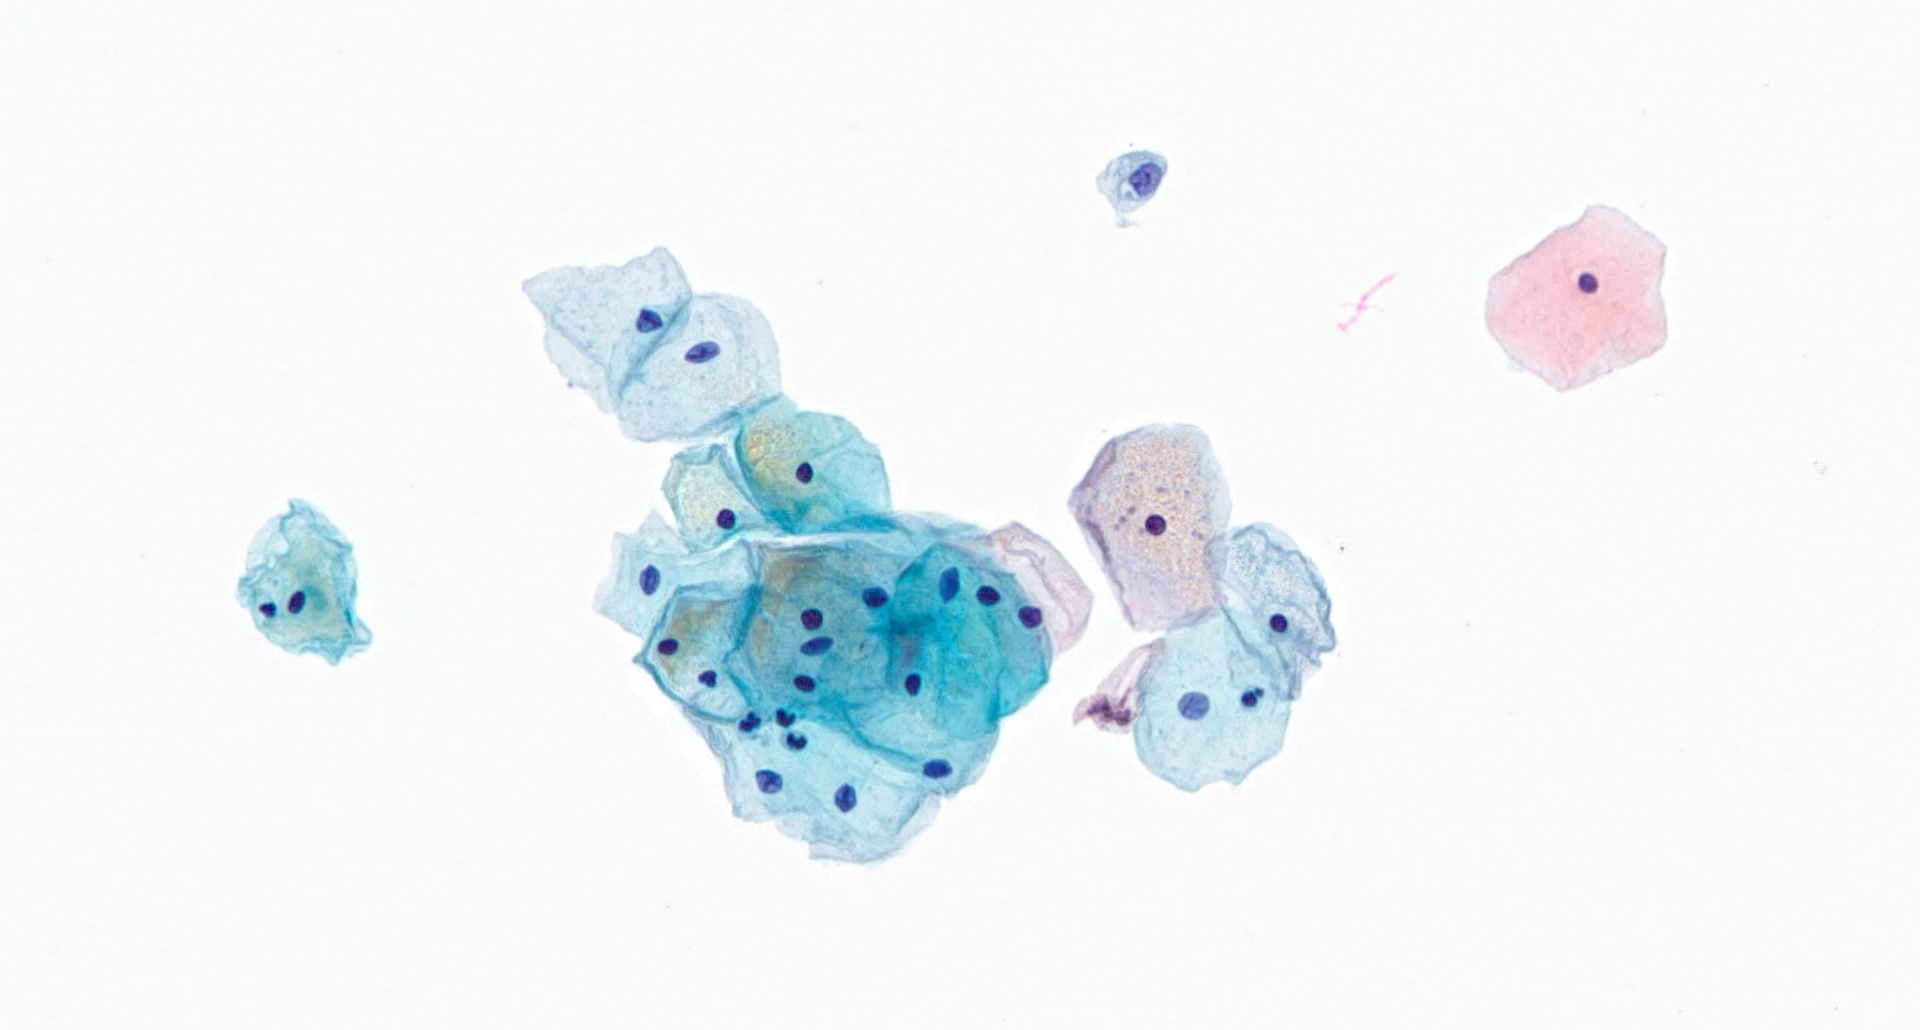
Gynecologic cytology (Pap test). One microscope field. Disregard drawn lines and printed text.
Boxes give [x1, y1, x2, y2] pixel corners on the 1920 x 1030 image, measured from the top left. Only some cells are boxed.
- [198, 439, 440, 699]: superficial squamous cell(s)
- [1442, 180, 1701, 453]: superficial squamous cell(s)